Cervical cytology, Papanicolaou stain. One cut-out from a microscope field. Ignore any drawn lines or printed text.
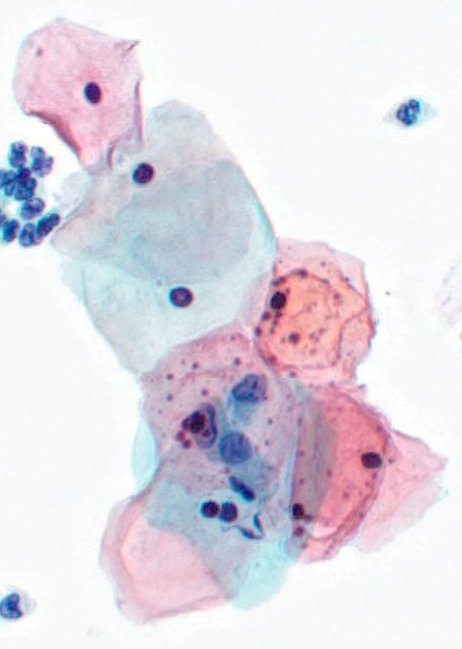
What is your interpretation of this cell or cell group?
Read as superficial squamous cell(s).